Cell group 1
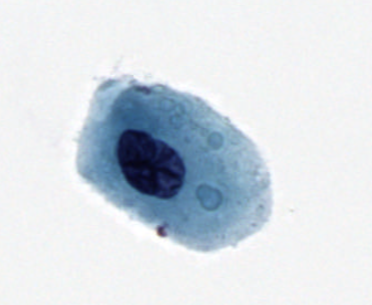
Cervical cytology, Papanicolaou stain.
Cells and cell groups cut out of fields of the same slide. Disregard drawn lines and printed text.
Interpretation: atypical squamous cells of undetermined significance (ASC-US).
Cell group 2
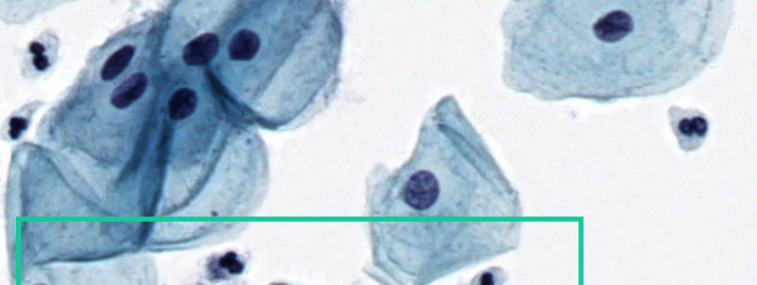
This shows intermediate squamous cell(s).
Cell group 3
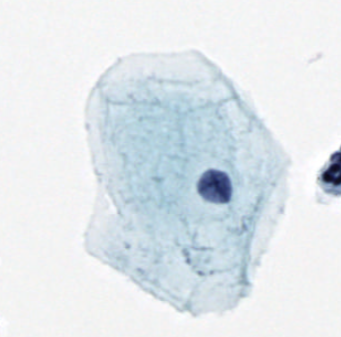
The finding here is intermediate squamous cell(s).
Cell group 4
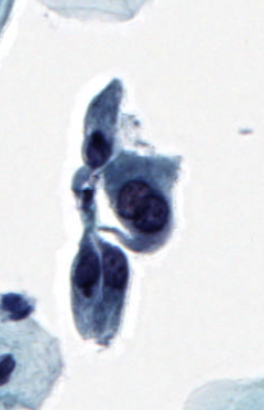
This shows endocervical cell(s).
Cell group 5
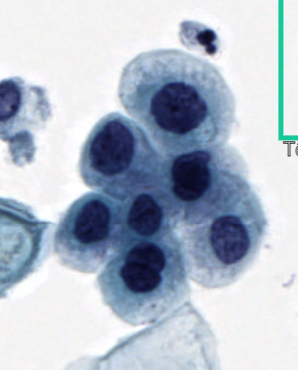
Atypical squamous cells, cannot exclude HSIL (ASC-H). Category: epithelial cell abnormality, squamous.